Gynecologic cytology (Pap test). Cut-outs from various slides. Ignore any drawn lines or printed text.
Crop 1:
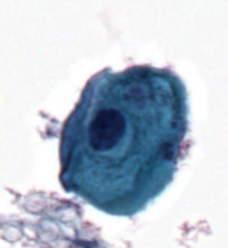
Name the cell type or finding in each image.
Parabasal cell(s).
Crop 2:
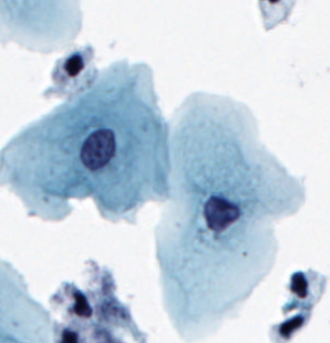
Intermediate squamous cell(s).
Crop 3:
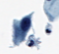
Squamous metaplasia. Category: non-neoplastic finding.
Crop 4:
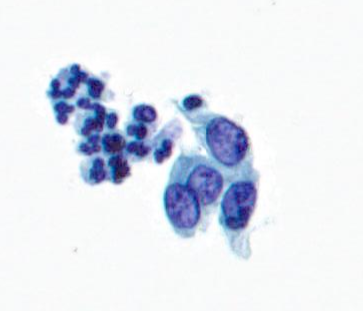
HSIL.
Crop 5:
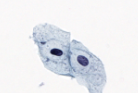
This shows intermediate squamous cell(s).
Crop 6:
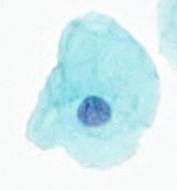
Intermediate squamous cell(s). Category: normal cellular component.